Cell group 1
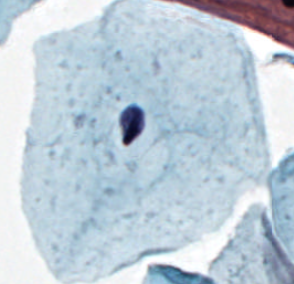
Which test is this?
Pap test, light microscopy.
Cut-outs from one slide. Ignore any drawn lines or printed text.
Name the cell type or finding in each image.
This shows intermediate squamous cell(s).
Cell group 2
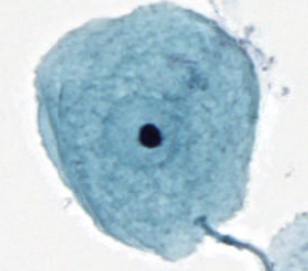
Interpretation: intermediate squamous cell(s).
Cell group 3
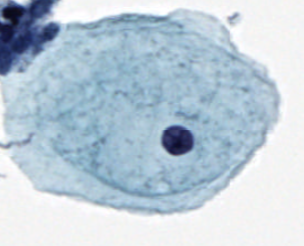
The finding here is intermediate squamous cell(s).
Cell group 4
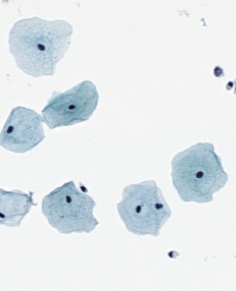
The finding here is intermediate squamous cell(s).
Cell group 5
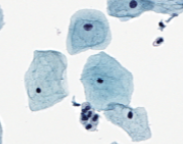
The finding here is intermediate squamous cell(s).
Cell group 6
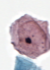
Superficial squamous cell(s). Category: normal cellular component.
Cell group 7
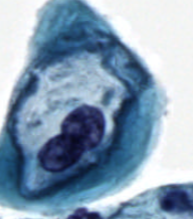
Seen here: low-grade squamous intraepithelial lesion (LSIL) (category: epithelial cell abnormality, squamous).
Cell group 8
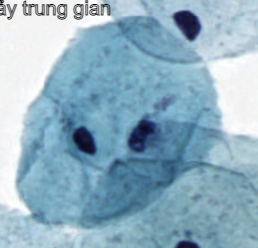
Seen here: intermediate squamous cell(s) (category: normal cellular component).